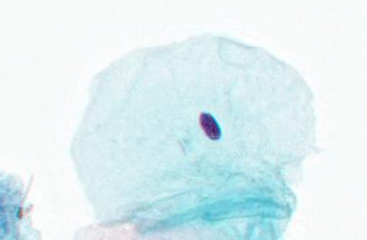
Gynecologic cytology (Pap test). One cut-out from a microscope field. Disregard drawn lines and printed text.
Superficial squamous cell(s).